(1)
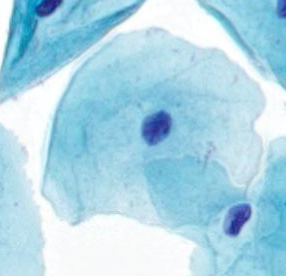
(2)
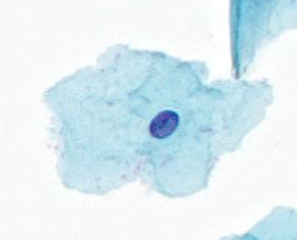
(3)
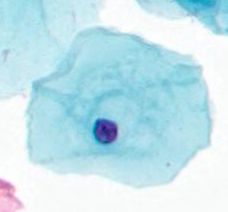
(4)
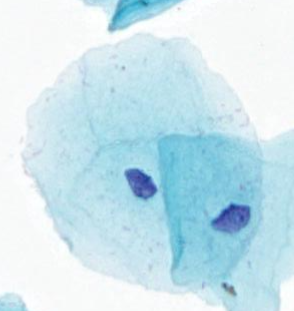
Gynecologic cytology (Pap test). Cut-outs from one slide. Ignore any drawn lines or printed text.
Image 1: intermediate squamous cell(s)
Image 2: intermediate squamous cell(s)
Image 3: intermediate squamous cell(s)
Image 4: intermediate squamous cell(s)